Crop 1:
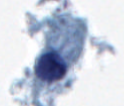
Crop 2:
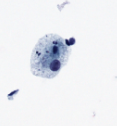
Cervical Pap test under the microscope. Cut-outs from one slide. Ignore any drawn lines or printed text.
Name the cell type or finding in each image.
Crop 1: endocervical glandular cell(s)
Crop 2: intermediate squamous cell(s)